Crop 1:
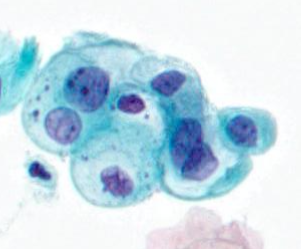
Gynecologic cytology (Pap test).
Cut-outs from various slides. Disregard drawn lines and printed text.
{"finding": "ASC-H", "category": "epithelial cell abnormality, squamous"}
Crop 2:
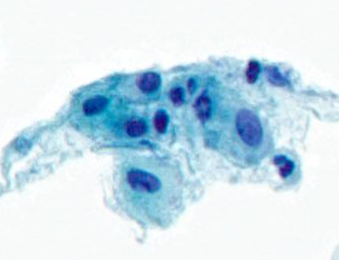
{"finding": "squamous metaplasia", "category": "non-neoplastic finding"}
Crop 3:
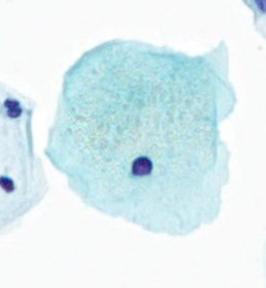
{"finding": "superficial squamous cell(s)", "category": "normal cellular component"}
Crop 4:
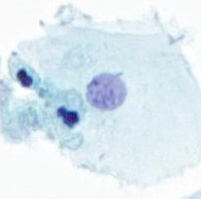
{"finding": "intermediate squamous cell(s)", "category": "normal cellular component"}